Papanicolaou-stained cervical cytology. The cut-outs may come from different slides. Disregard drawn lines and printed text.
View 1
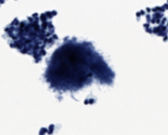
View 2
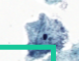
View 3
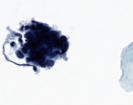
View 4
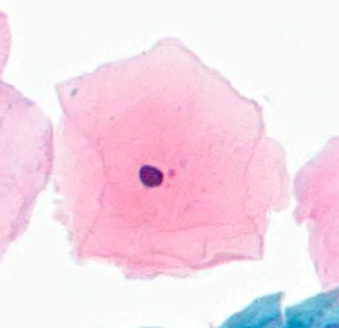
View 1: Actinomyces spp.
View 2: Gardnerella vaginalis (shift in flora suggestive of bacterial vaginosis)
View 3: HSIL
View 4: superficial squamous cell(s)